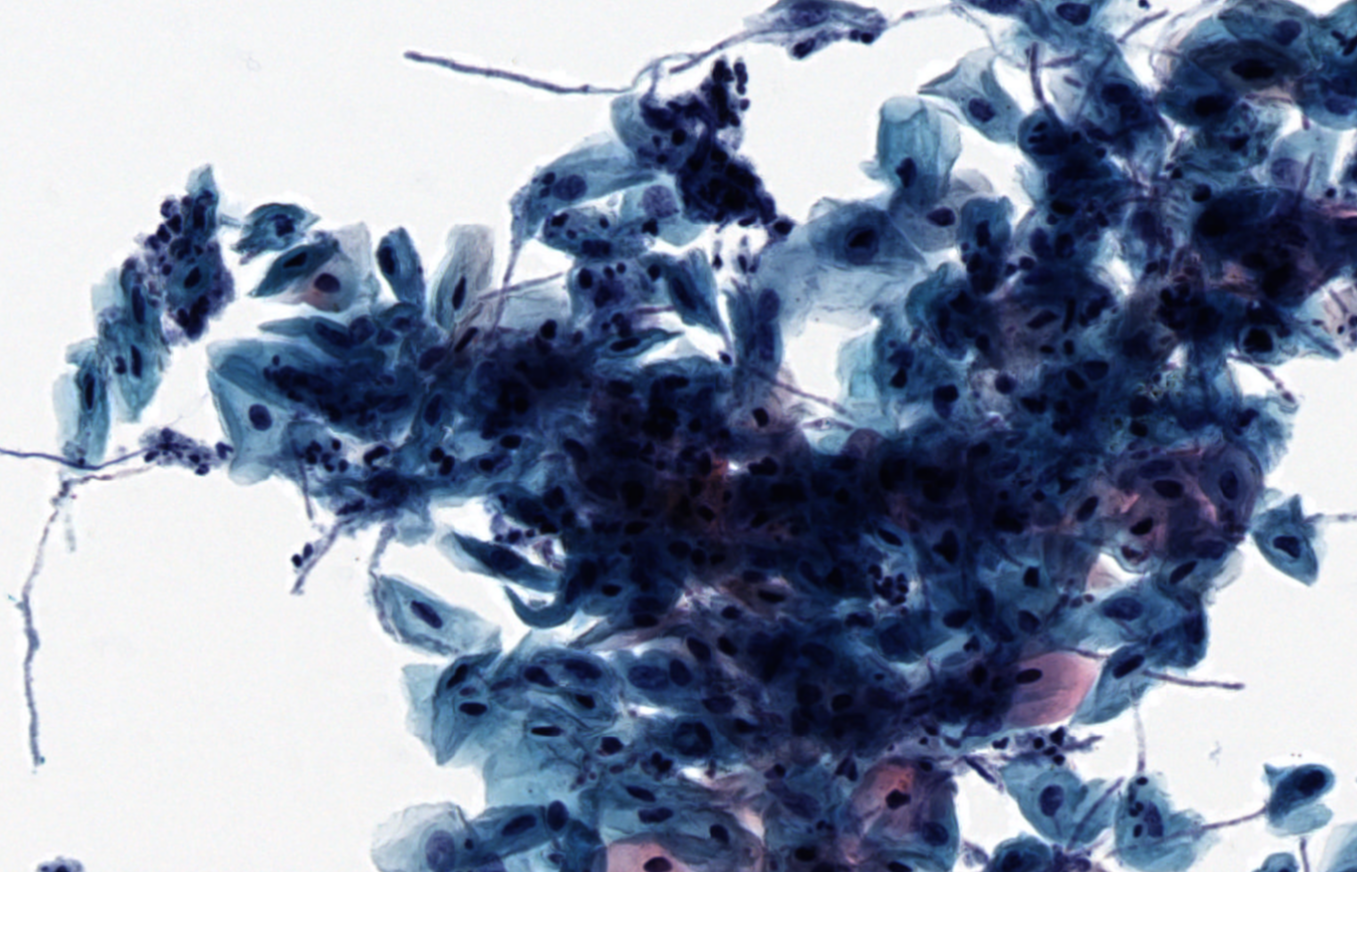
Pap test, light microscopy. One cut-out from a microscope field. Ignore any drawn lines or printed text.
{"finding": "Candida spp.", "category": "organism"}